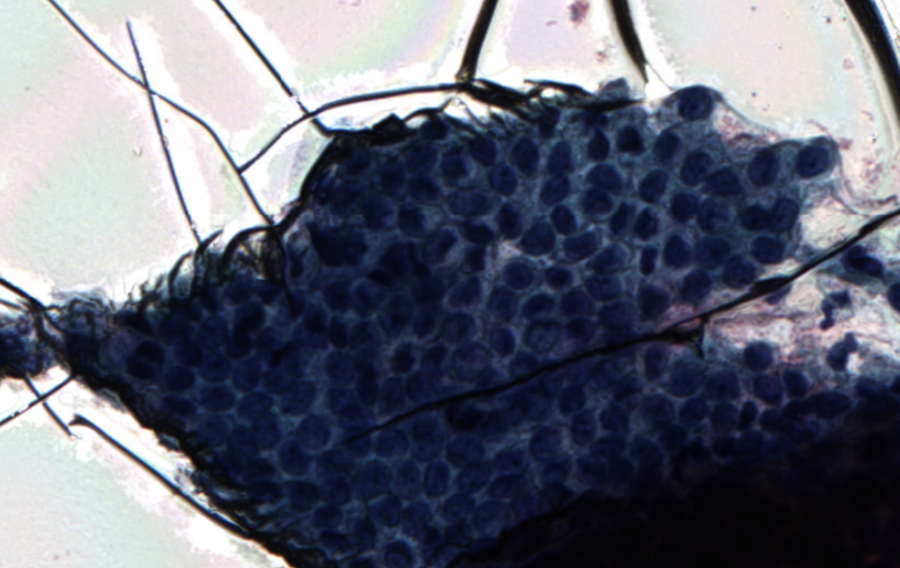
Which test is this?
Cervical cytology, Papanicolaou stain.
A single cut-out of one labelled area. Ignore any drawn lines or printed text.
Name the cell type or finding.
This shows endocervical glandular cell(s).